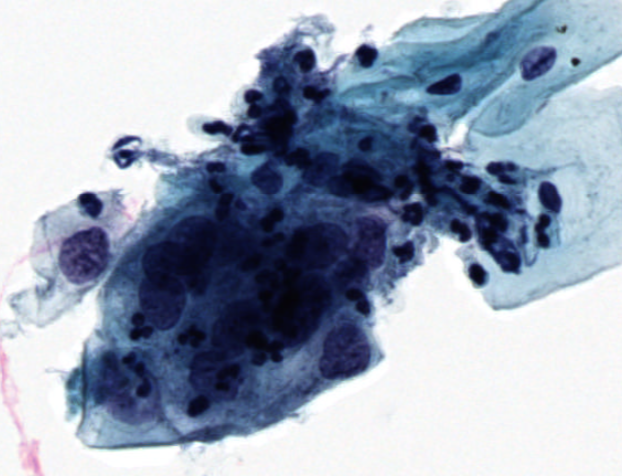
Pap test, light microscopy.
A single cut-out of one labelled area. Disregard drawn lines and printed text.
{"finding": "ASC-H", "category": "epithelial cell abnormality, squamous"}